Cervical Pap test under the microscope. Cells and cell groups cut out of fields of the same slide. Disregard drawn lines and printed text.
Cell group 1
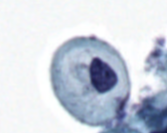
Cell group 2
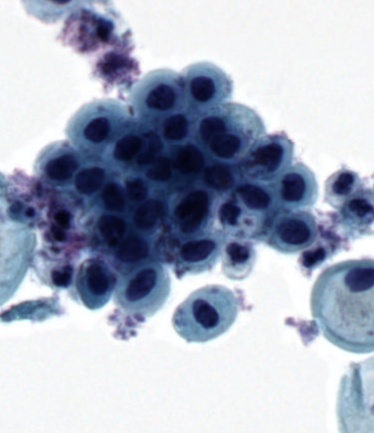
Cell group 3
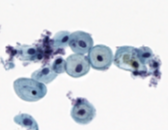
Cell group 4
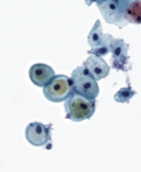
Cell group 1: parabasal cell(s)
Cell group 2: HSIL
Cell group 3: parabasal cell(s)
Cell group 4: parabasal cell(s)